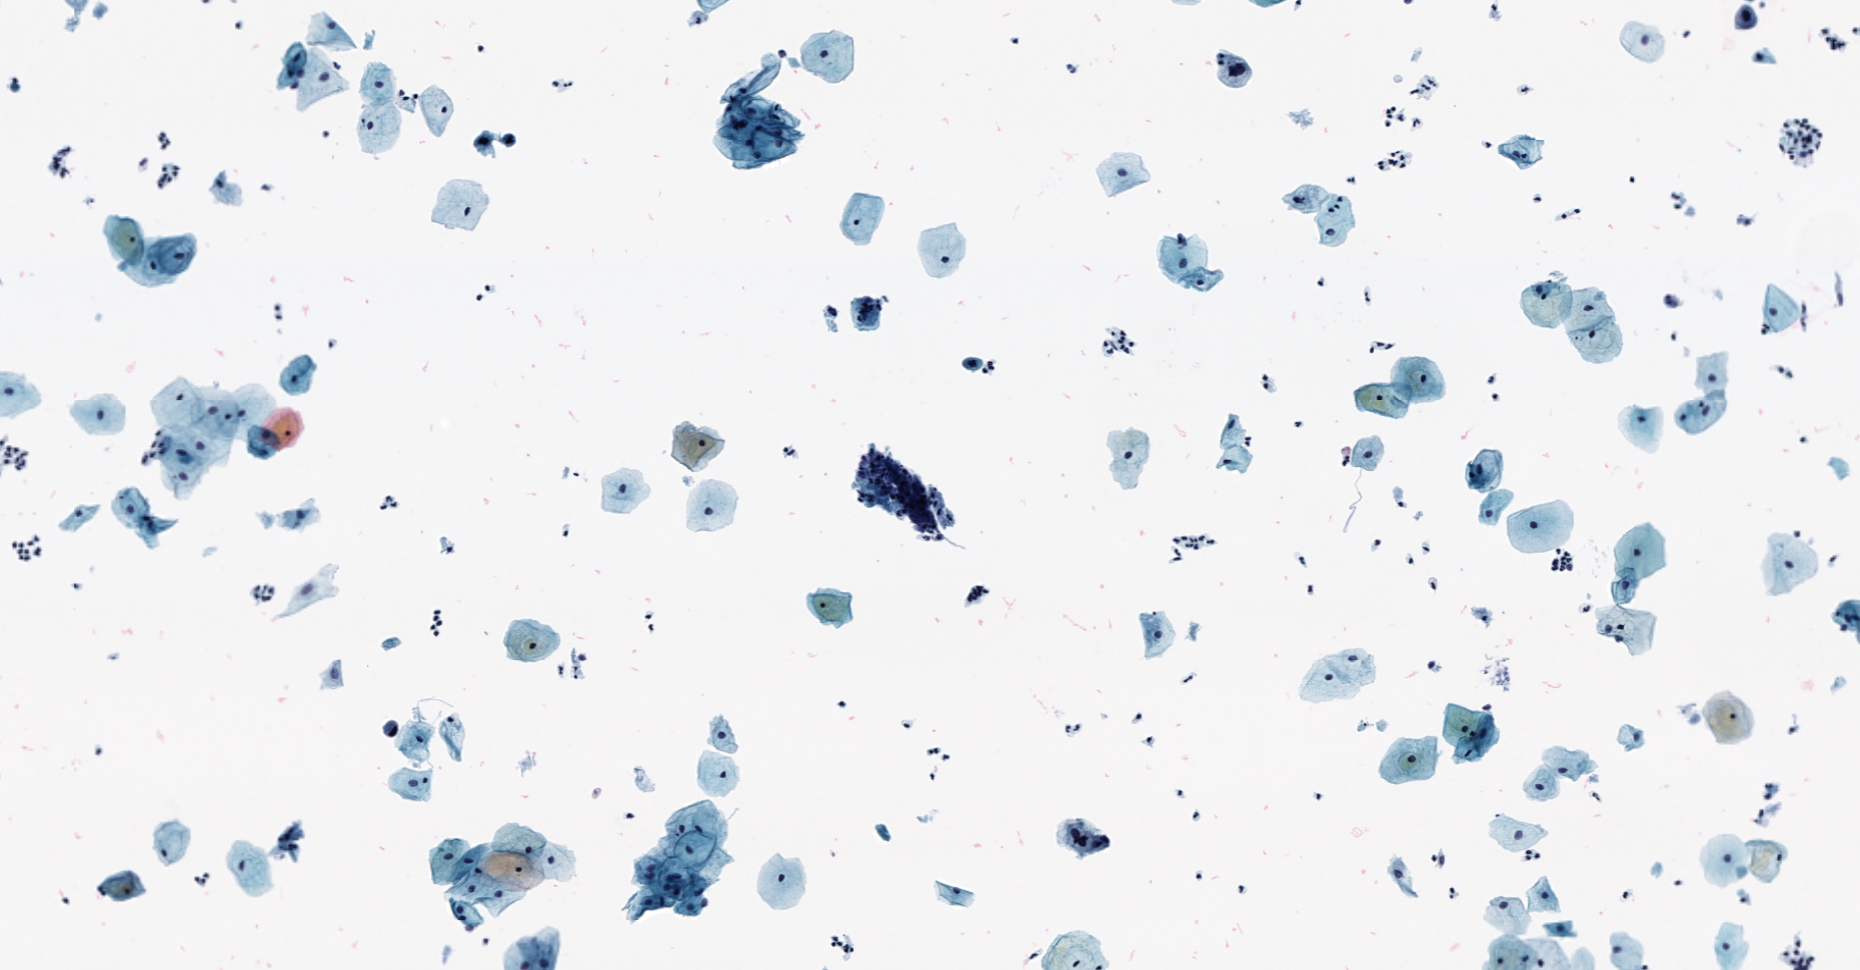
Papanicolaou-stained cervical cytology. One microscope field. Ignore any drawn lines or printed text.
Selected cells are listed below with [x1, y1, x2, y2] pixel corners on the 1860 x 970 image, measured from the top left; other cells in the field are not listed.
- [800, 427, 981, 549]: neutrophil(s)
- [1336, 377, 1434, 427]: pregnancy-associated change